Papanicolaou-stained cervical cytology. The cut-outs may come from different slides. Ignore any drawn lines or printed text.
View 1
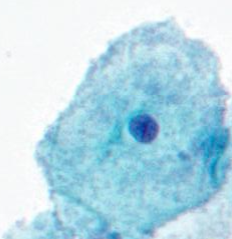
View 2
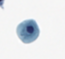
View 1: shift in flora suggestive of bacterial vaginosis
View 2: squamous metaplasia